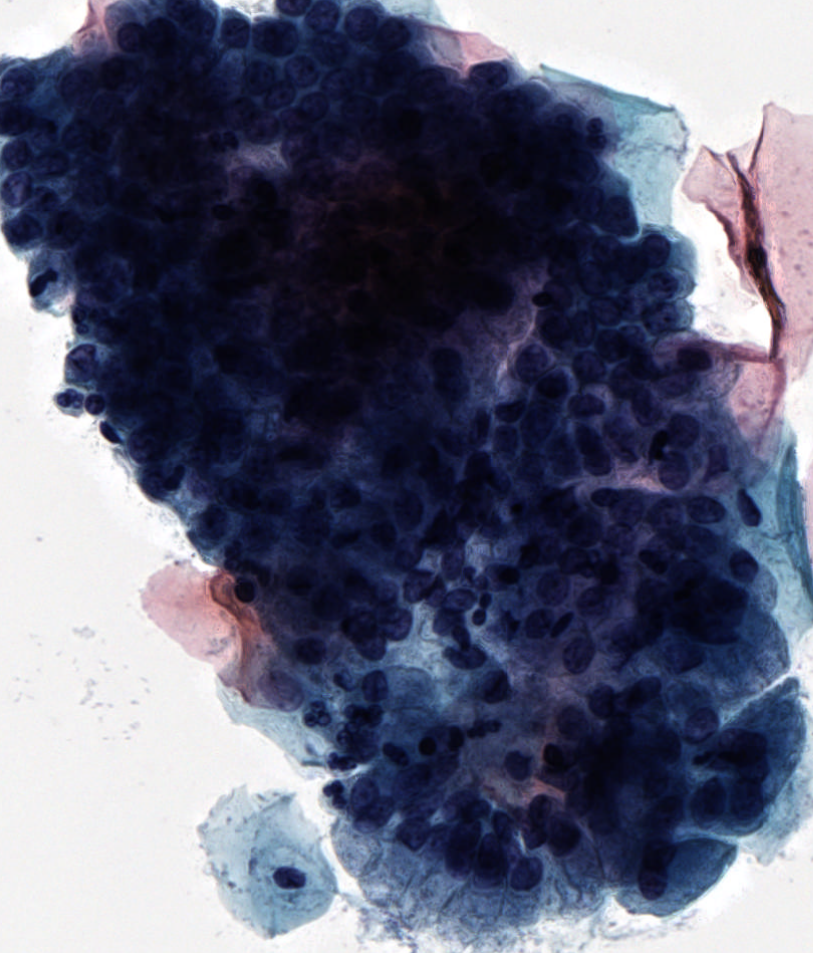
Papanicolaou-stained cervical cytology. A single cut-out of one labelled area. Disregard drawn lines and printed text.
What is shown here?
This shows endocervical cell(s).